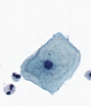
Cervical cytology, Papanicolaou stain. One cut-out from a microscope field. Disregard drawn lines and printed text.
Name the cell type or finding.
Interpretation: intermediate squamous cell(s).